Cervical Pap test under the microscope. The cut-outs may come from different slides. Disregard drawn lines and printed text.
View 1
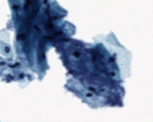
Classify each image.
Read as Gardnerella vaginalis (shift in flora suggestive of bacterial vaginosis).
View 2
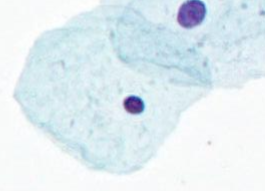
Superficial squamous cell(s).
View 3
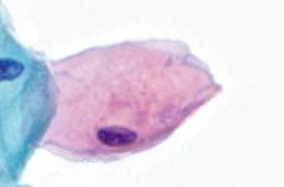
Superficial squamous cell(s).
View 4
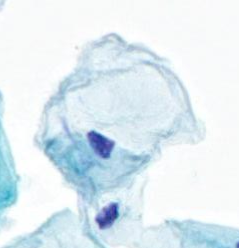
This shows intermediate squamous cell(s).
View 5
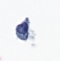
This shows atypical squamous cells, cannot exclude HSIL (ASC-H).